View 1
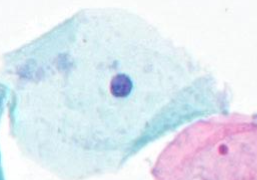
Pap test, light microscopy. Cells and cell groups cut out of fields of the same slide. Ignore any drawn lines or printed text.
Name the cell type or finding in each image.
Intermediate squamous cell(s). Category: normal cellular component.
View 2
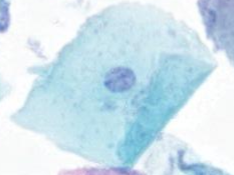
Intermediate squamous cell(s).
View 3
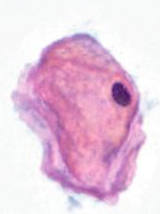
Interpretation: superficial squamous cell(s).
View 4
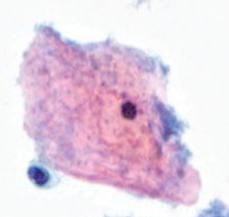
The finding here is superficial squamous cell(s).
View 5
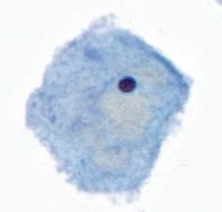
Gardnerella vaginalis (shift in flora suggestive of bacterial vaginosis).
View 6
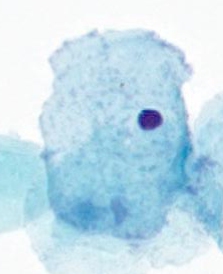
Intermediate squamous cell(s).
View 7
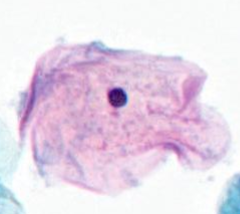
Seen here: superficial squamous cell(s) (category: normal cellular component).
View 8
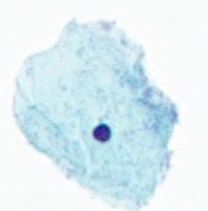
The finding here is intermediate squamous cell(s).